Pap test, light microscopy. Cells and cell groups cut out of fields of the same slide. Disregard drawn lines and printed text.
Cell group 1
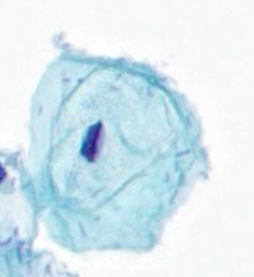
This shows superficial squamous cell(s).
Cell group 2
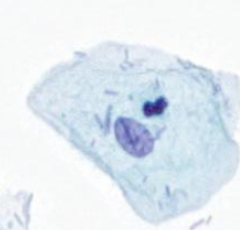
Interpretation: intermediate squamous cell(s).
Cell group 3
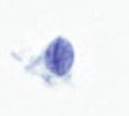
Interpretation: lymphocyte(s).
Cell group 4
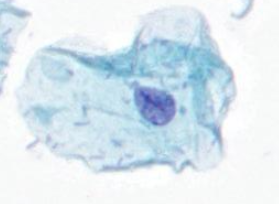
Seen here: intermediate squamous cell(s) (category: normal cellular component).
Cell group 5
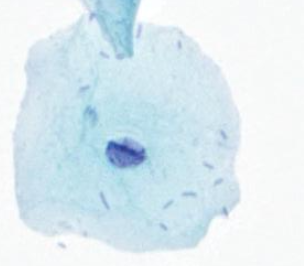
The finding here is intermediate squamous cell(s).